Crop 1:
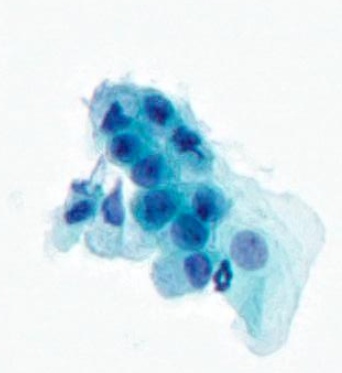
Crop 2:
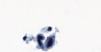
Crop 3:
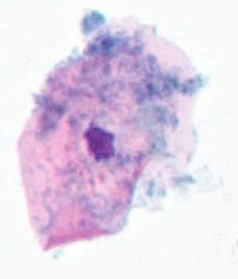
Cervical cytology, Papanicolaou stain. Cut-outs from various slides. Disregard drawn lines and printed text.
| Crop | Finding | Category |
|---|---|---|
| 1 | squamous metaplasia | non-neoplastic finding |
| 2 | neutrophil(s) | - |
| 3 | Gardnerella vaginalis (shift in flora suggestive of bacterial vaginosis) | organism |